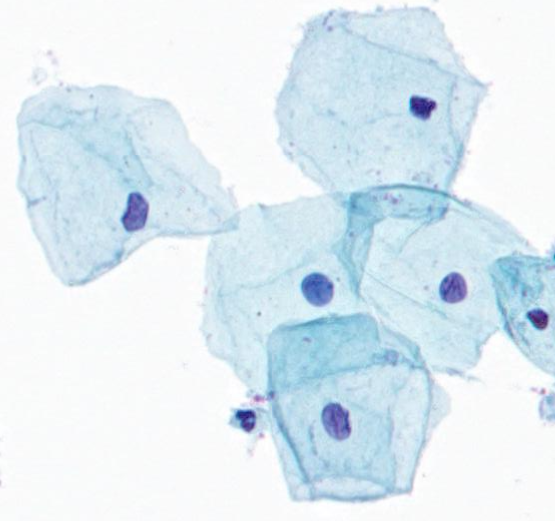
Pap test, light microscopy.
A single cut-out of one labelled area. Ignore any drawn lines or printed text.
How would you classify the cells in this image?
The finding here is intermediate squamous cell(s).